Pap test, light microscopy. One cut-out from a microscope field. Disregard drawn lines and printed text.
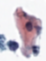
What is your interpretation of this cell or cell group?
Interpretation: keratotic change.